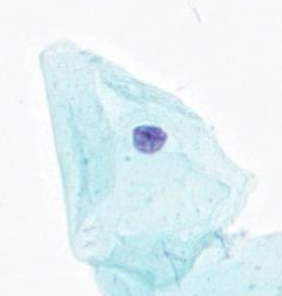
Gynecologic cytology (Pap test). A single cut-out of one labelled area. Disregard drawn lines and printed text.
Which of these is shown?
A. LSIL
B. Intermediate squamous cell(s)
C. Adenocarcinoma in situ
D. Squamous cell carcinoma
B. Intermediate squamous cell(s)